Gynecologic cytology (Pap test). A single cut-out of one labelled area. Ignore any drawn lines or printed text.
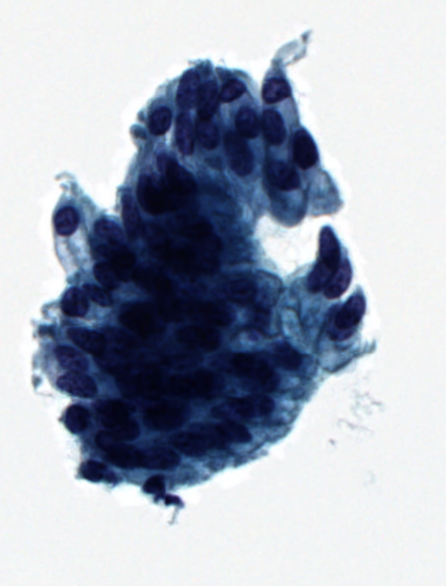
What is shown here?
This shows endocervical cell(s).